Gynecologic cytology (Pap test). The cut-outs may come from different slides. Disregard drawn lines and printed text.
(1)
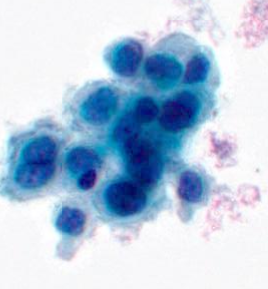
This shows HSIL.
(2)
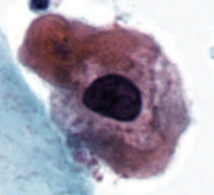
Seen here: low-grade squamous intraepithelial lesion (LSIL) (category: epithelial cell abnormality, squamous).
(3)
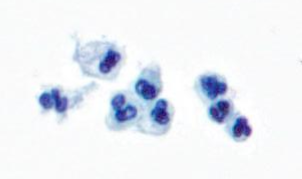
Read as polymorphonuclear neutrophil(s).
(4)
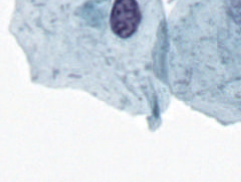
Intermediate squamous cell(s).
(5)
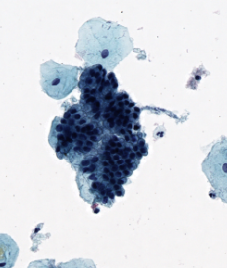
Read as endocervical cell(s).
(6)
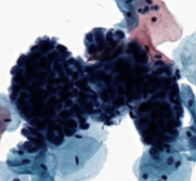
Seen here: adenocarcinoma in situ (AIS) (category: epithelial cell abnormality, glandular).